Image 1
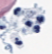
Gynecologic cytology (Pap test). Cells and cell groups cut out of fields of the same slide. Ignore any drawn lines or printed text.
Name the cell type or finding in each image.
Neutrophil(s).
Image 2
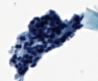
This shows neutrophil(s).
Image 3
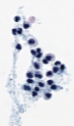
Read as neutrophil(s).
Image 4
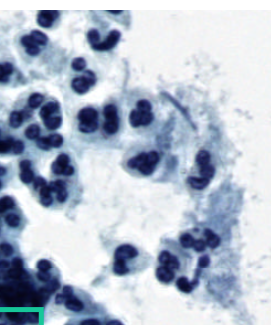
The finding here is neutrophil(s).